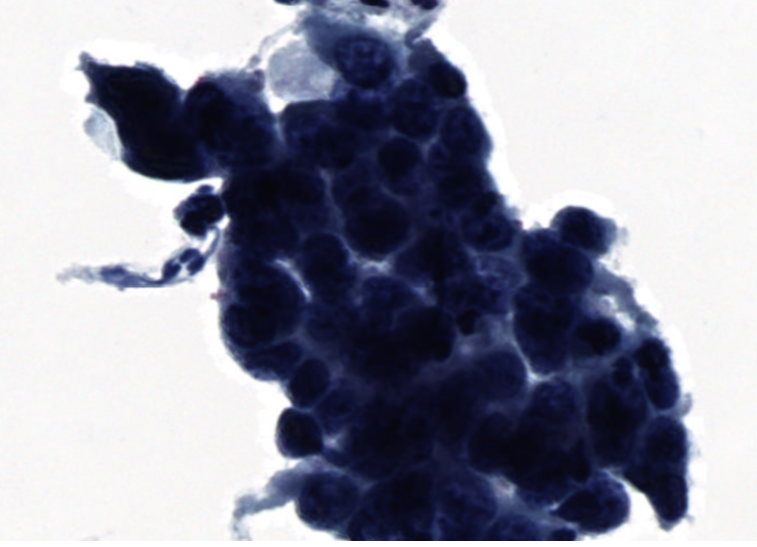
Pap test, light microscopy.
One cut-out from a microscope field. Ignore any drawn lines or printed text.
Read as high-grade squamous intraepithelial lesion (HSIL).